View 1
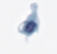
Gynecologic cytology (Pap test).
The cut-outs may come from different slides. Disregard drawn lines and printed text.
{"finding": "intermediate squamous cell(s)", "category": "normal cellular component"}
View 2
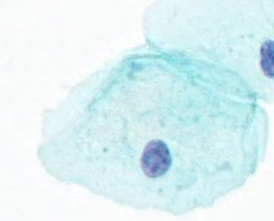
{"finding": "intermediate squamous cell(s)", "category": "normal cellular component"}
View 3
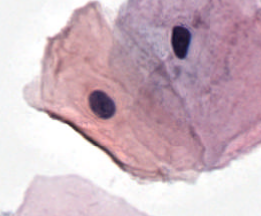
{"finding": "superficial squamous cell(s)", "category": "normal cellular component"}